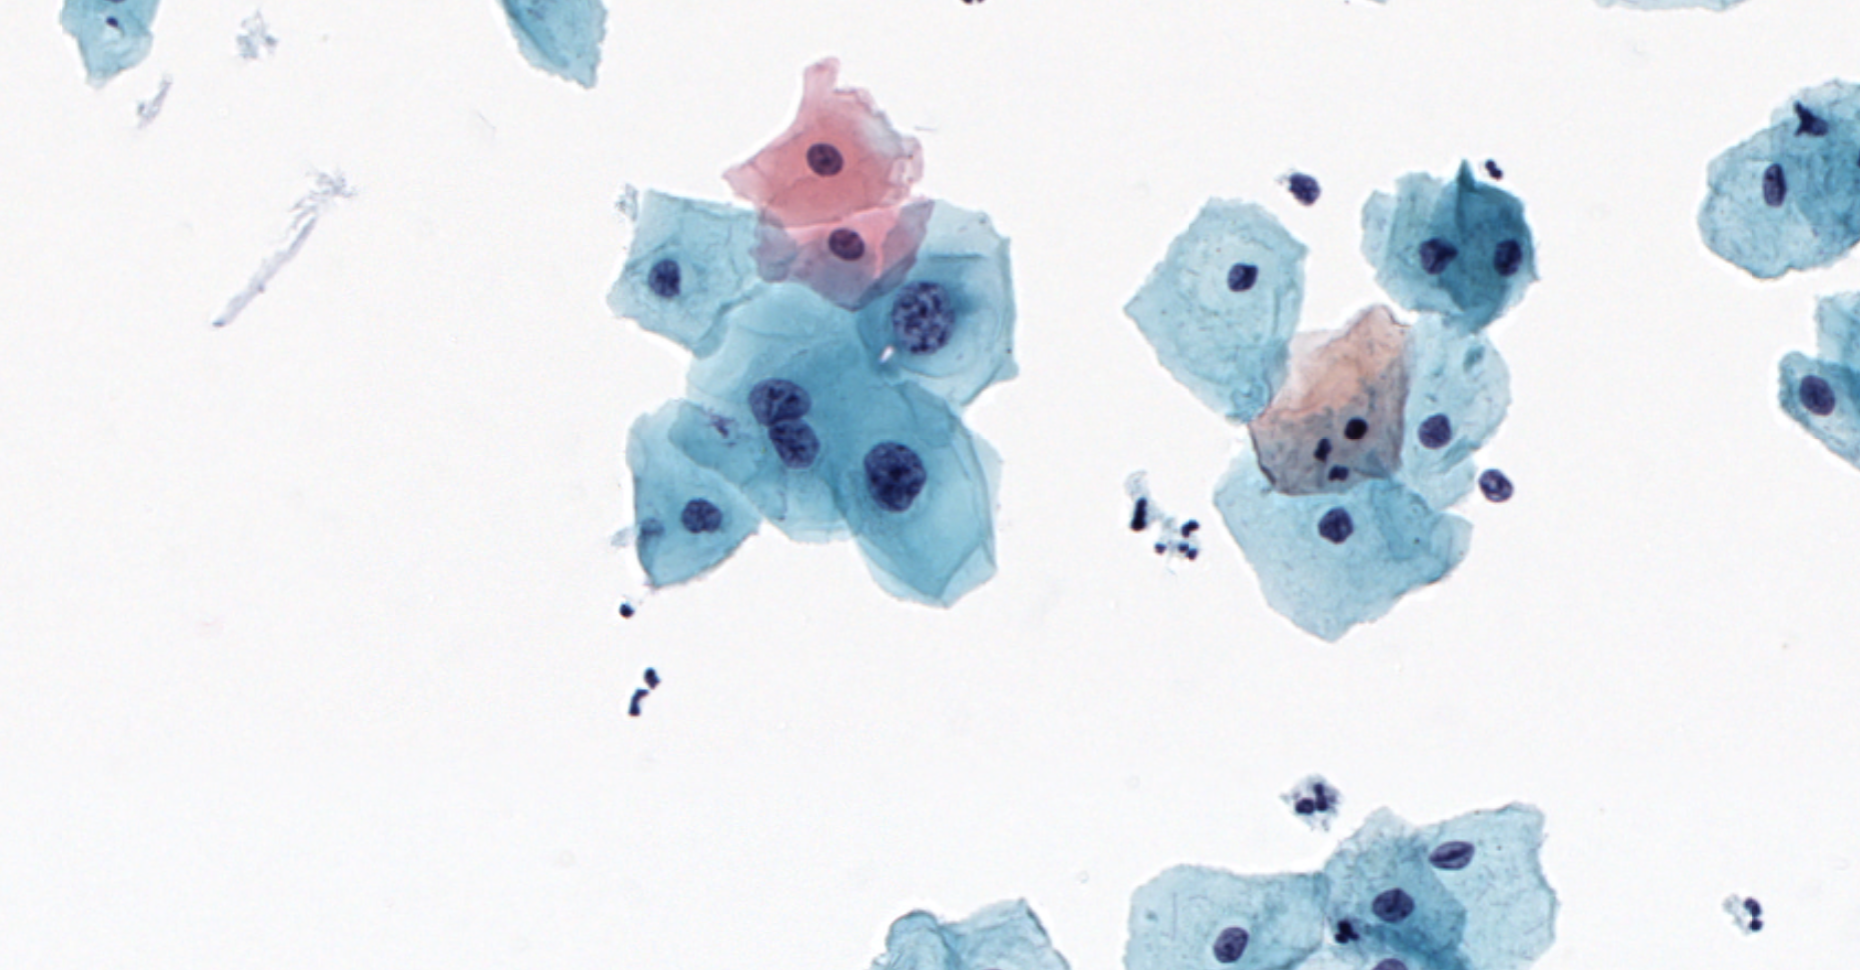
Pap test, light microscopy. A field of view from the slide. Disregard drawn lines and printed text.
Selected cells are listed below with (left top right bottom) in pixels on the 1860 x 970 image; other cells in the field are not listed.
1. LSIL: (531 143 1042 648)